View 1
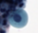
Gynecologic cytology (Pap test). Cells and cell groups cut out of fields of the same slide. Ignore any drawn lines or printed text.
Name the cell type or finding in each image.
Read as parabasal cell(s).
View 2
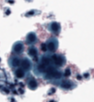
Interpretation: parabasal cell(s).
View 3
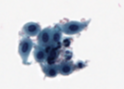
Seen here: squamous metaplasia (category: non-neoplastic finding).
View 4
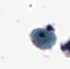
The finding here is parabasal cell(s).
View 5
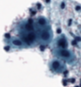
Interpretation: squamous metaplasia.